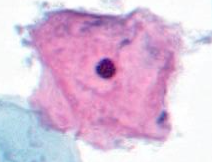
Gynecologic cytology (Pap test).
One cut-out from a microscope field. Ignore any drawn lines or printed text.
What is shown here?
Superficial squamous cell(s).